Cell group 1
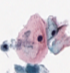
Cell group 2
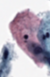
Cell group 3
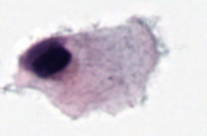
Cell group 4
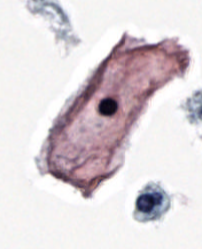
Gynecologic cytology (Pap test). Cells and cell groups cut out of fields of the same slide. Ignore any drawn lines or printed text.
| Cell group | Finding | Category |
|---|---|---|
| 1 | superficial squamous cell(s) | normal cellular component |
| 2 | superficial squamous cell(s) | normal cellular component |
| 3 | superficial squamous cell(s) | normal cellular component |
| 4 | superficial squamous cell(s) | normal cellular component |